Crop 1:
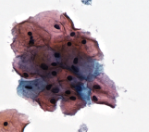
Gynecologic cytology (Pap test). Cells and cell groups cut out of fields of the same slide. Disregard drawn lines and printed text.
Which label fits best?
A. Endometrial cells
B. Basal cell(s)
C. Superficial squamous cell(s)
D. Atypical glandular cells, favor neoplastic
C. Superficial squamous cell(s)
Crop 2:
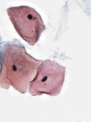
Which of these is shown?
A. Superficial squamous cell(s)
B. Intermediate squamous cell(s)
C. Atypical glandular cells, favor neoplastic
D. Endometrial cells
A. Superficial squamous cell(s)